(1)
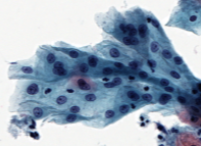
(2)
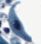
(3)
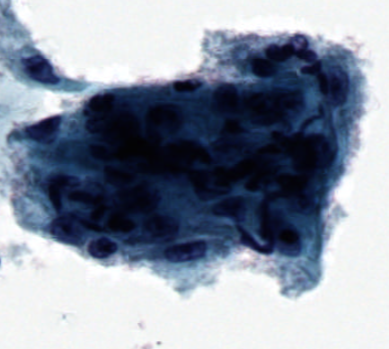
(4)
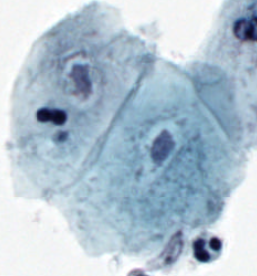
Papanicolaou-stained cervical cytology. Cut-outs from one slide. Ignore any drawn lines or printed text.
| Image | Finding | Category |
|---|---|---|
| 1 | parabasal cell(s) | normal cellular component |
| 2 | squamous metaplasia | non-neoplastic finding |
| 3 | squamous cell(s) with repair | non-neoplastic finding |
| 4 | squamous cell(s) with a perinuclear halo | - |